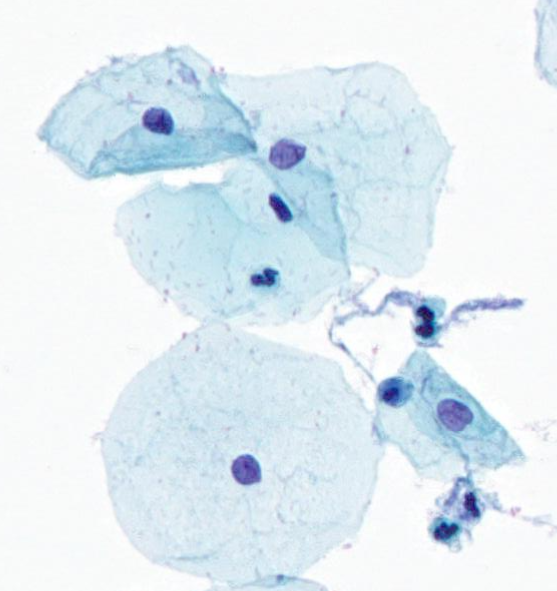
Gynecologic cytology (Pap test).
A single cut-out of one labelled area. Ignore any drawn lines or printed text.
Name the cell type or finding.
The finding here is intermediate squamous cell(s).